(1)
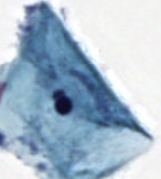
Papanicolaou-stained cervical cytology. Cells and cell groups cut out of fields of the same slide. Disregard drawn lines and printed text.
{"finding": "superficial squamous cell(s)", "category": "normal cellular component"}
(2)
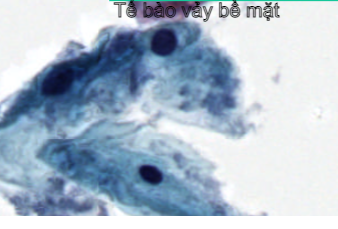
{"finding": "ASC-US", "category": "epithelial cell abnormality, squamous"}
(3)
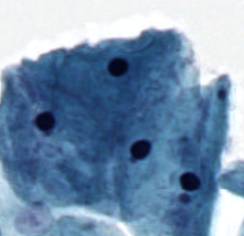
{"finding": "intermediate squamous cell(s)", "category": "normal cellular component"}
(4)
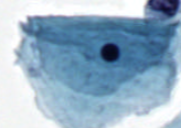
{"finding": "superficial squamous cell(s)", "category": "normal cellular component"}
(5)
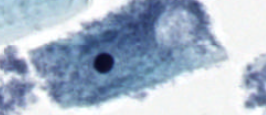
{"finding": "Gardnerella vaginalis", "category": "organism"}
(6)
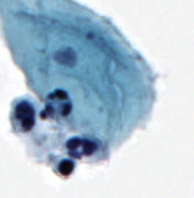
{"finding": "superficial squamous cell(s)", "category": "normal cellular component"}